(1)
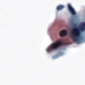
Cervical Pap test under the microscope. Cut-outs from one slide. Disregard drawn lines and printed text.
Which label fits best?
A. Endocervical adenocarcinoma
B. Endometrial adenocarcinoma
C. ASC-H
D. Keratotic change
D. Keratotic change
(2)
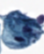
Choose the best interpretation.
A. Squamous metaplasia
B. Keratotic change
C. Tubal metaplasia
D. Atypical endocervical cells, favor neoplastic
A. Squamous metaplasia